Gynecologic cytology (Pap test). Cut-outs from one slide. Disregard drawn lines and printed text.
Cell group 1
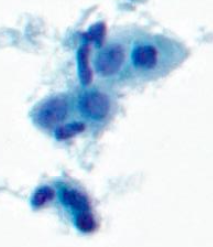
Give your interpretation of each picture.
Parabasal cell(s). Category: normal cellular component.
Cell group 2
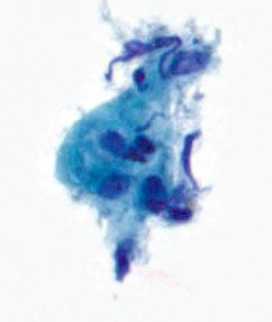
Parabasal cell(s). Category: normal cellular component.
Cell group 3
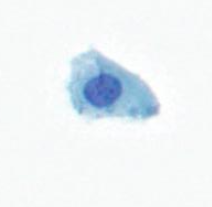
Read as parabasal cell(s).
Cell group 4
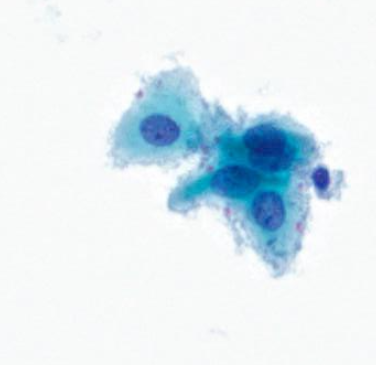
Read as parabasal cell(s).